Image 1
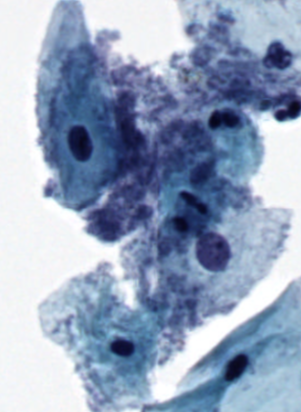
Pap test, light microscopy.
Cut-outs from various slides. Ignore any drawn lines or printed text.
This shows shift in flora suggestive of bacterial vaginosis.
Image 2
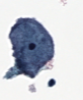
Read as shift in flora suggestive of bacterial vaginosis.
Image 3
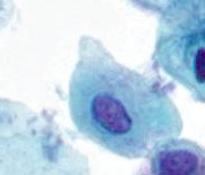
Interpretation: squamous metaplasia.
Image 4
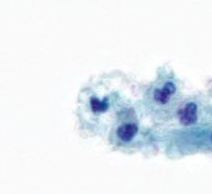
Read as polymorphonuclear neutrophil(s).
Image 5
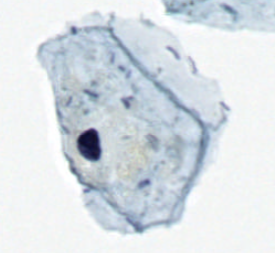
Superficial squamous cell(s).